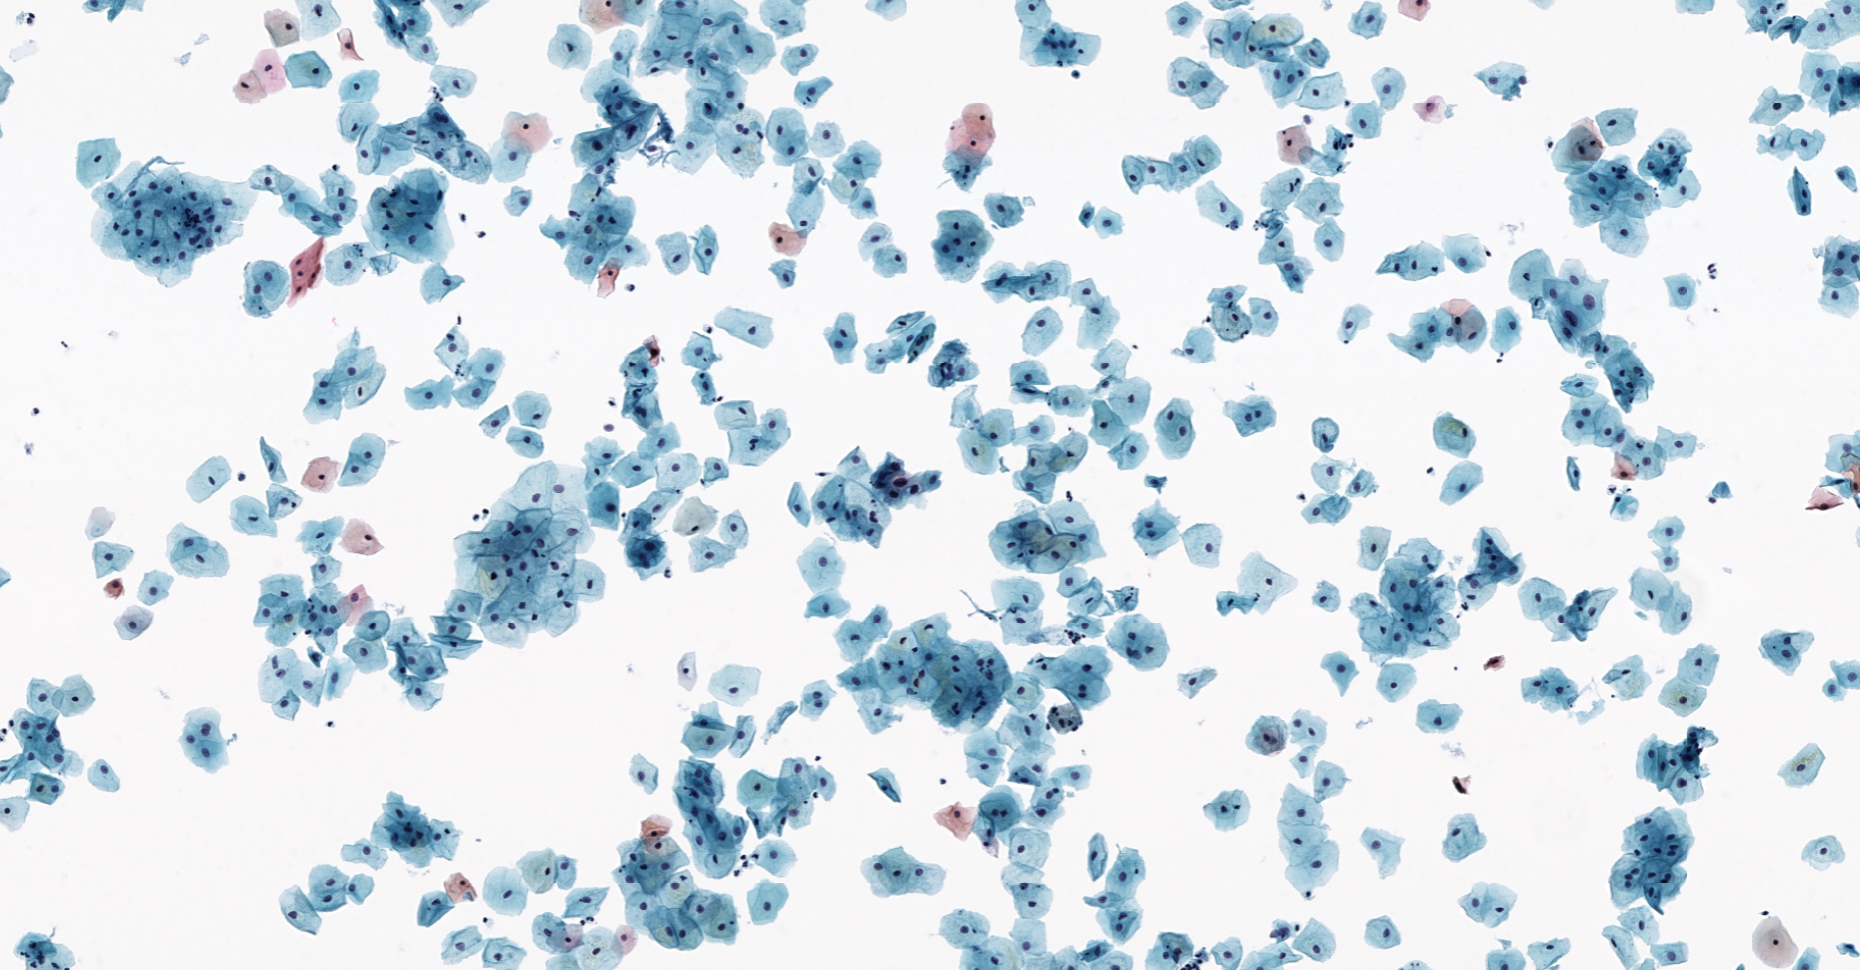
Cervical Pap test under the microscope.
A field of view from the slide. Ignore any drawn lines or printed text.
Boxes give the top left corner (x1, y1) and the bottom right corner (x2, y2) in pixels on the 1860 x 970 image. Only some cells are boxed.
1. ASC-H: x1=857, y1=427, x2=992, y2=519